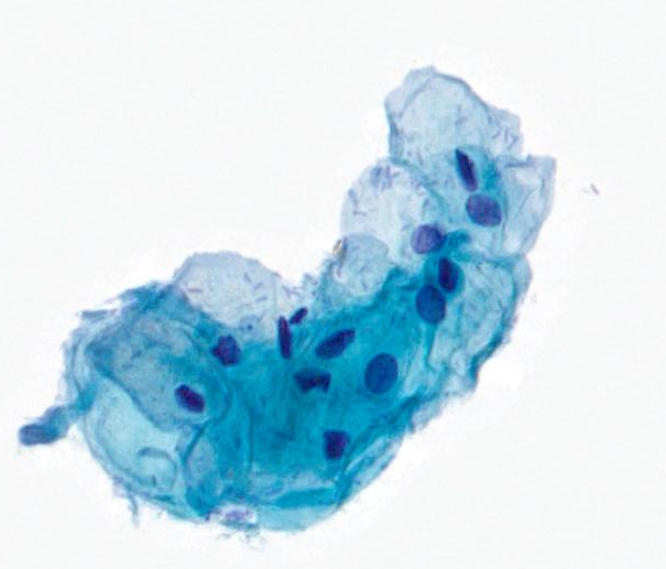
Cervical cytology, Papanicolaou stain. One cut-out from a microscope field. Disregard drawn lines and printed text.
Finding: intermediate squamous cell(s)
Category: normal cellular component